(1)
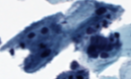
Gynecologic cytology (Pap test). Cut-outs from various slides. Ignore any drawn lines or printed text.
This shows Gardnerella vaginalis.
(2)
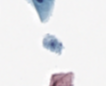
Trichomonas vaginalis. Category: organism.
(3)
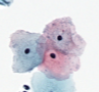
Seen here: superficial squamous cell(s) (category: normal cellular component).
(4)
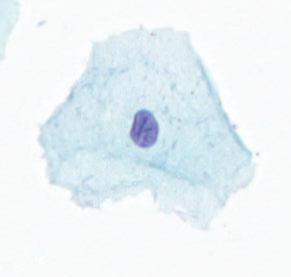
Read as intermediate squamous cell(s).
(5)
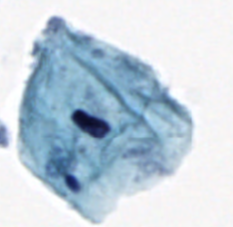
This shows superficial squamous cell(s).